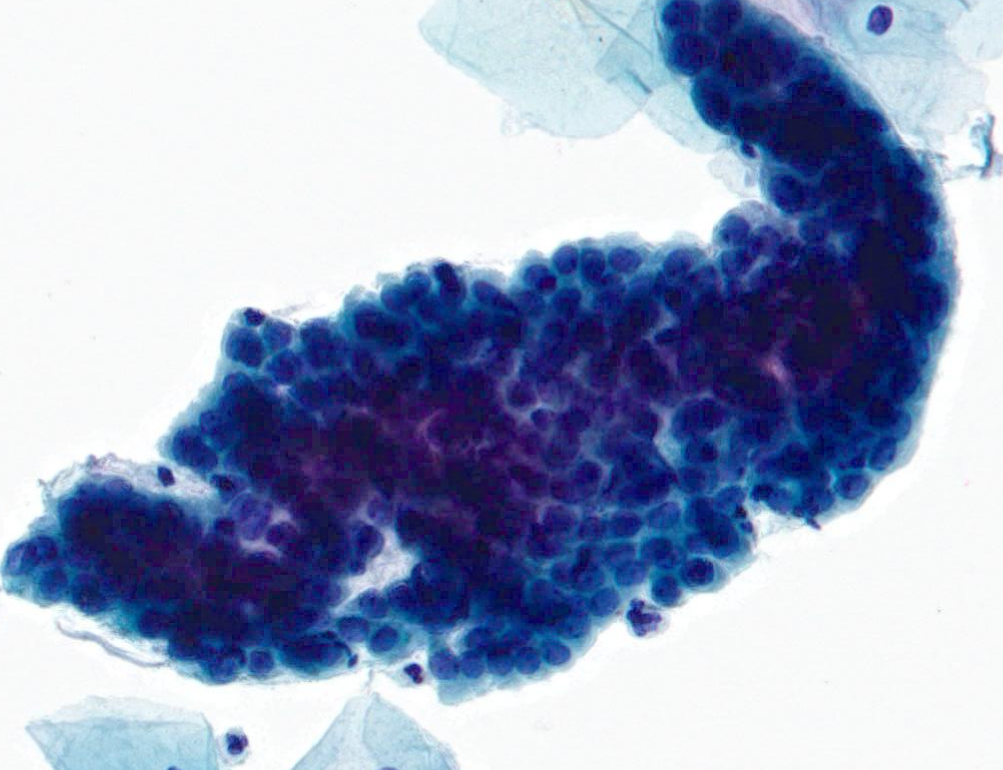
Pap test, light microscopy.
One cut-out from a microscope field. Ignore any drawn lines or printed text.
Endocervical cell(s).